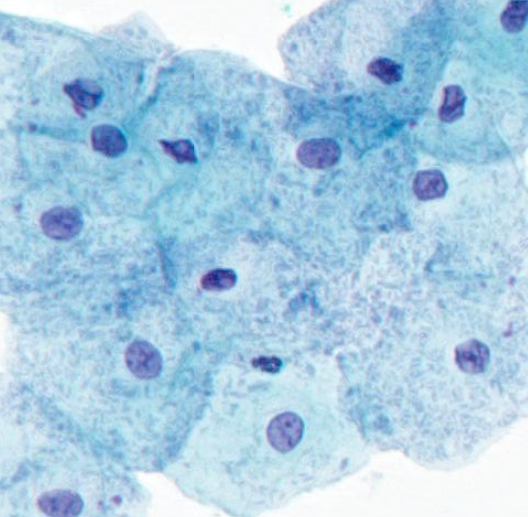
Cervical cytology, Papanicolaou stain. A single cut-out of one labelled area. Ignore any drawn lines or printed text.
{"finding": "Gardnerella vaginalis", "category": "organism"}